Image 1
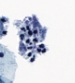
Pap test, light microscopy.
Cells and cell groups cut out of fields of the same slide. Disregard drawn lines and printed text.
Polymorphonuclear neutrophil(s).
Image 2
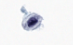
Interpretation: HSIL.
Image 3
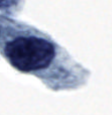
This shows HSIL.
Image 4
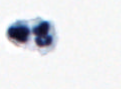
This shows polymorphonuclear neutrophil(s).
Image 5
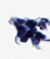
HSIL.